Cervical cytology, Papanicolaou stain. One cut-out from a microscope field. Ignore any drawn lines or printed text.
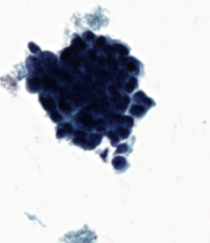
This shows endometrial cells.